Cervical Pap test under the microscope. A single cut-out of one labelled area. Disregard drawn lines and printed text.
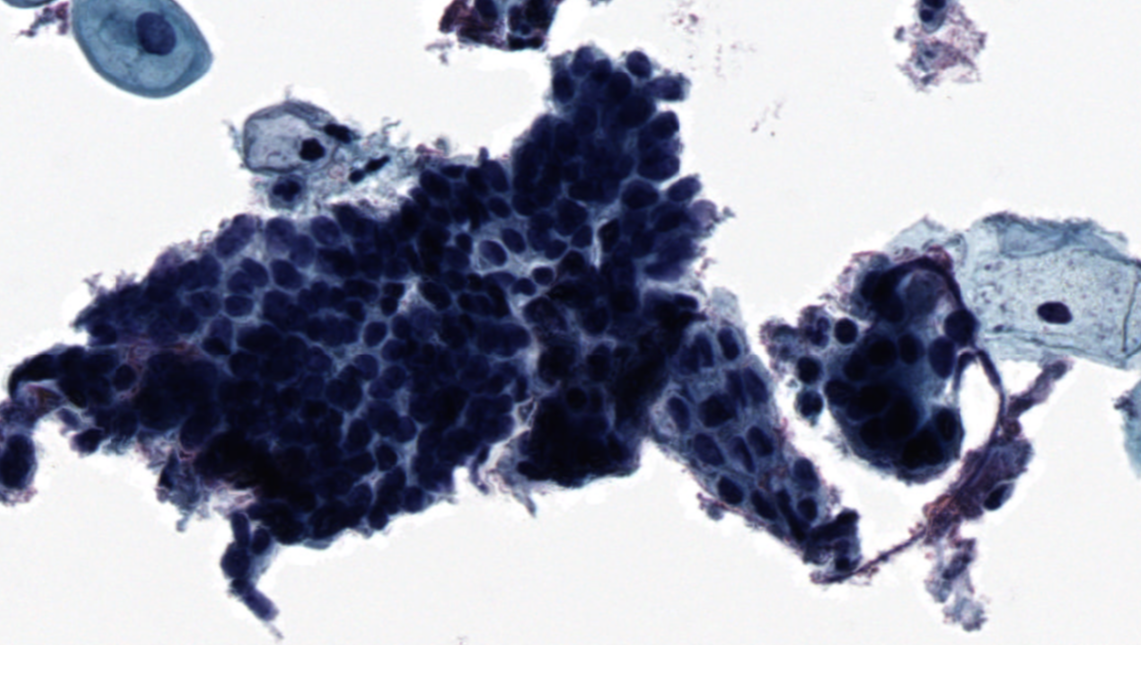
Seen here: endocervical cell(s) (category: normal cellular component).